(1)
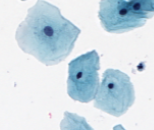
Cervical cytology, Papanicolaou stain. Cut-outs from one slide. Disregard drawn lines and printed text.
Finding: intermediate squamous cell(s)
Category: normal cellular component
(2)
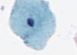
Finding: intermediate squamous cell(s)
Category: normal cellular component
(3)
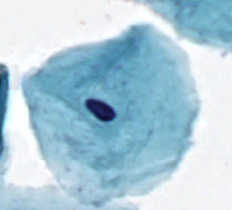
Finding: intermediate squamous cell(s)
Category: normal cellular component
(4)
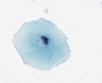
Finding: intermediate squamous cell(s)
Category: normal cellular component
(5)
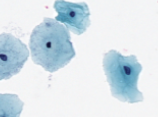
Finding: intermediate squamous cell(s)
Category: normal cellular component
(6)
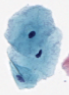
Finding: intermediate squamous cell(s)
Category: normal cellular component
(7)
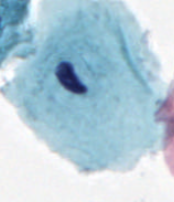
Finding: intermediate squamous cell(s)
Category: normal cellular component
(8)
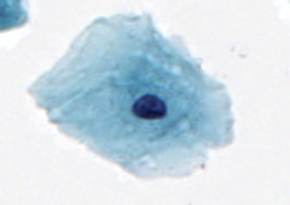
Finding: intermediate squamous cell(s)
Category: normal cellular component